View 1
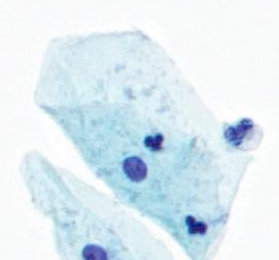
Cervical cytology, Papanicolaou stain.
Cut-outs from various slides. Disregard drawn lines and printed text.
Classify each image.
Interpretation: intermediate squamous cell(s).
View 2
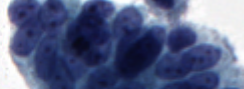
Seen here: endocervical adenocarcinoma (category: epithelial cell abnormality, glandular).
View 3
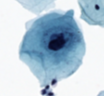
Interpretation: low-grade squamous intraepithelial lesion (LSIL).
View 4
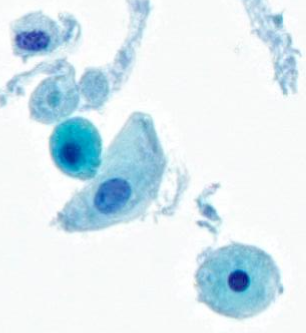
Squamous metaplasia.